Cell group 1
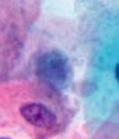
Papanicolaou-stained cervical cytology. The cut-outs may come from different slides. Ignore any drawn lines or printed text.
Read as Trichomonas vaginalis.
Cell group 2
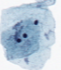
Interpretation: intermediate squamous cell(s).
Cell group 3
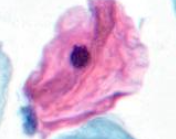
The finding here is superficial squamous cell(s).
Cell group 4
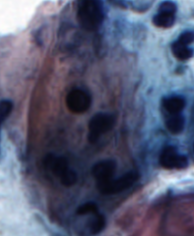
Interpretation: superficial squamous cell(s).
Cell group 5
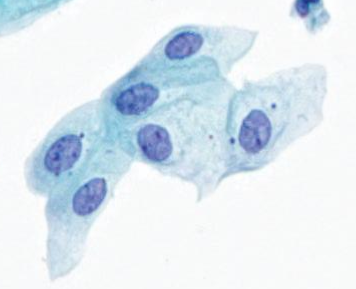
Read as ASC-H.
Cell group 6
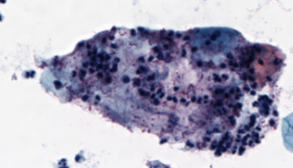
This shows shift in flora suggestive of bacterial vaginosis.